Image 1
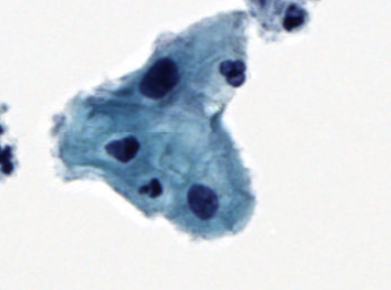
Gynecologic cytology (Pap test).
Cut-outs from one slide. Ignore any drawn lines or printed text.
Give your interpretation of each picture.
Seen here: ASC-US (category: epithelial cell abnormality, squamous).
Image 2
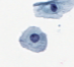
Parabasal cell(s).
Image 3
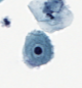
Read as squamous metaplasia.
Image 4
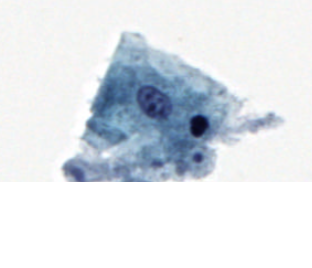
Intermediate squamous cell(s). Category: normal cellular component.
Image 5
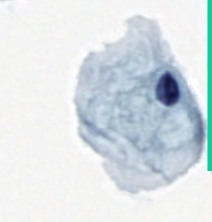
Read as intermediate squamous cell(s).